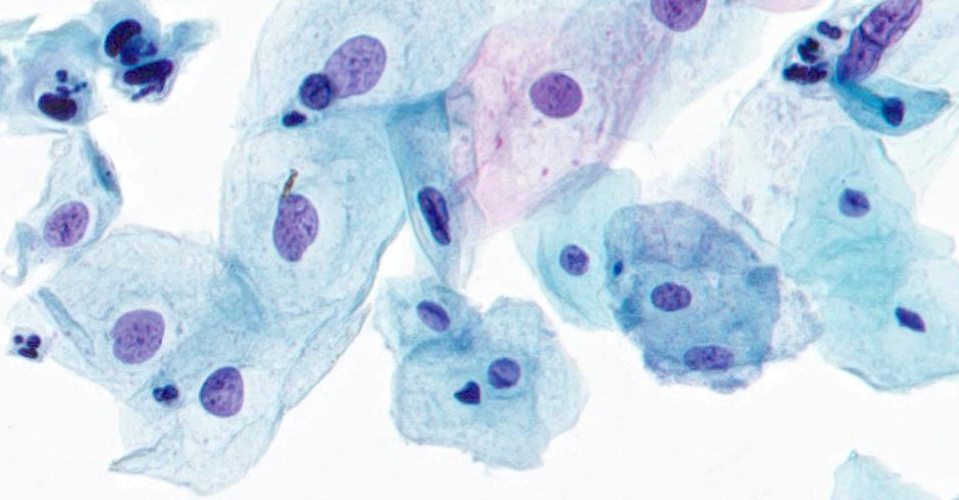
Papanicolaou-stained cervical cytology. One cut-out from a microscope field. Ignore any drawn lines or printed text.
ASC-US. Category: epithelial cell abnormality, squamous.